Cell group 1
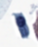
Papanicolaou-stained cervical cytology.
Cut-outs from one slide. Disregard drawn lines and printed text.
{"finding": "endocervical cell(s)", "category": "normal cellular component"}
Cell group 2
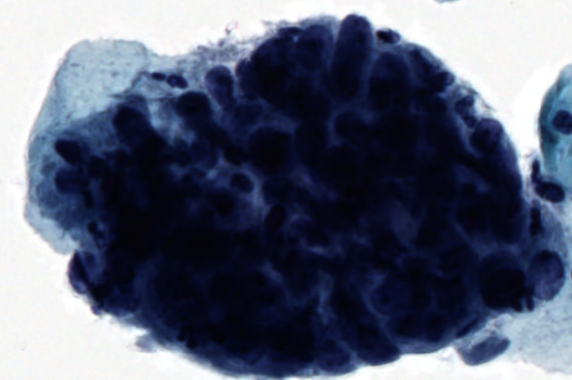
{"finding": "adenocarcinoma in situ", "category": "epithelial cell abnormality, glandular"}
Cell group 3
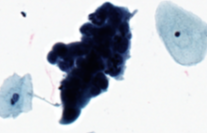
{"finding": "atypical glandular cells, favor neoplastic", "category": "epithelial cell abnormality, glandular"}